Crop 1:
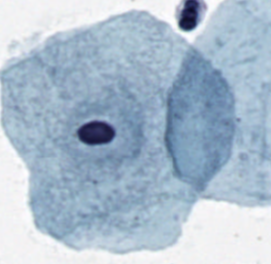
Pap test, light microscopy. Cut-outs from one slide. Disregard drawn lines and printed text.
The finding here is intermediate squamous cell(s).
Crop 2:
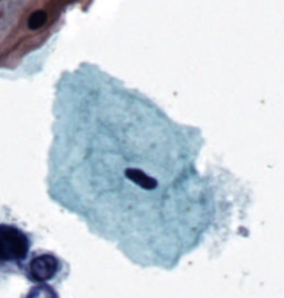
Superficial squamous cell(s).
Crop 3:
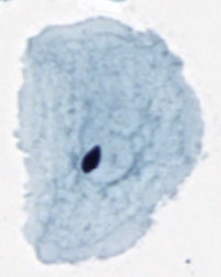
Superficial squamous cell(s).
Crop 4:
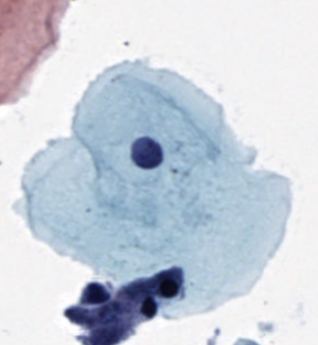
Intermediate squamous cell(s).
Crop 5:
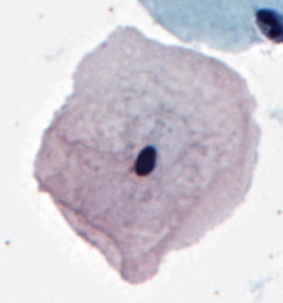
This shows superficial squamous cell(s).